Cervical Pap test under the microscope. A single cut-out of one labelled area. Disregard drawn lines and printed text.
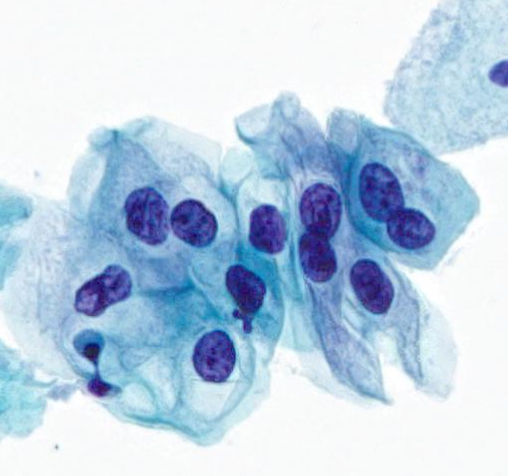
This shows LSIL.